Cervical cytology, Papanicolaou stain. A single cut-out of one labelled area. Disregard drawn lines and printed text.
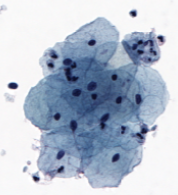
Finding: intermediate squamous cell(s)
Category: normal cellular component